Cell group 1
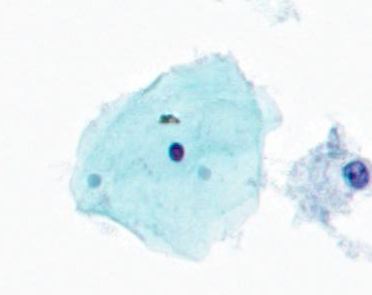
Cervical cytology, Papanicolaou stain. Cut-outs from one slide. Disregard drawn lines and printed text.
The finding here is superficial squamous cell(s).
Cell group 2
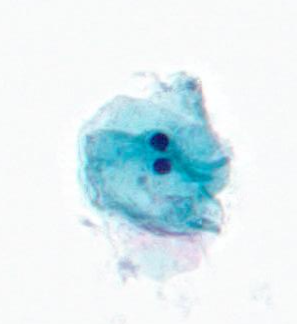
Read as superficial squamous cell(s).
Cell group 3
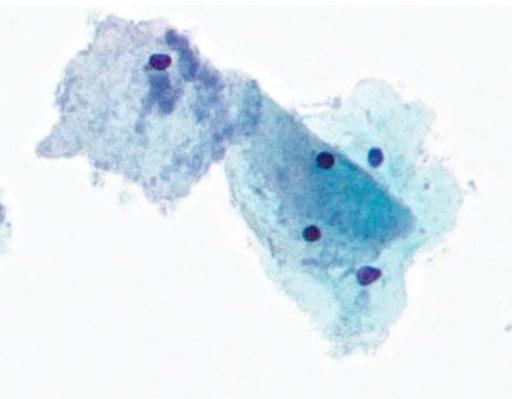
Shift in flora suggestive of bacterial vaginosis. Category: organism.
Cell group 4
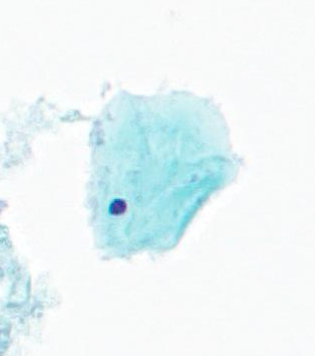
Seen here: superficial squamous cell(s) (category: normal cellular component).
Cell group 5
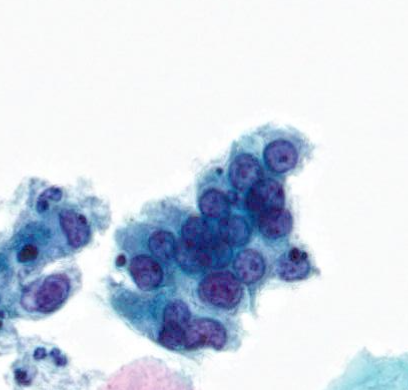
The finding here is endocervical glandular cell(s).